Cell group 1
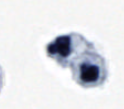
Pap test, light microscopy.
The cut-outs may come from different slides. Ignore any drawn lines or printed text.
This shows neutrophil(s).
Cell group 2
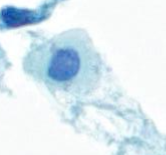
Seen here: squamous metaplasia (category: non-neoplastic finding).
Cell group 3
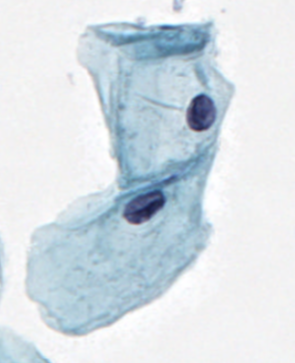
The finding here is intermediate squamous cell(s).
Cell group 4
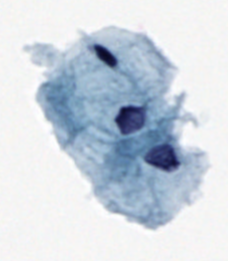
Intermediate squamous cell(s). Category: normal cellular component.
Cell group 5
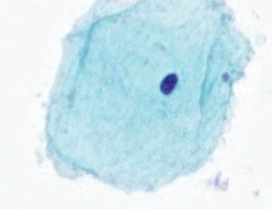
This shows superficial squamous cell(s).